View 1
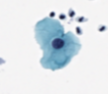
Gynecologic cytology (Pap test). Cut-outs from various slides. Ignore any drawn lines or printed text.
This shows intermediate squamous cell(s).
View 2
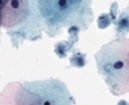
Interpretation: Trichomonas vaginalis.
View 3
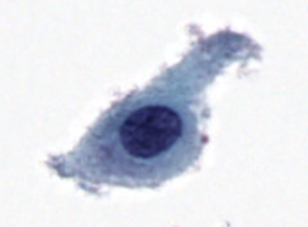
Interpretation: ASC-H.
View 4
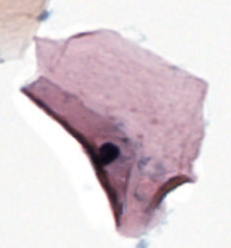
This shows superficial squamous cell(s).
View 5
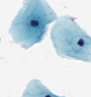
The finding here is intermediate squamous cell(s).